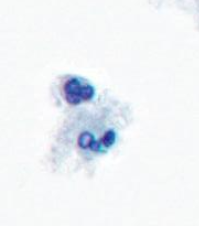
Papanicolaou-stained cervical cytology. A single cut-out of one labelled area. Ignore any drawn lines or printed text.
Interpretation: polymorphonuclear neutrophil(s).